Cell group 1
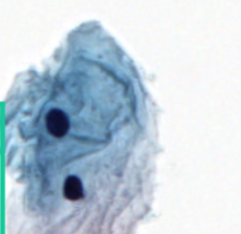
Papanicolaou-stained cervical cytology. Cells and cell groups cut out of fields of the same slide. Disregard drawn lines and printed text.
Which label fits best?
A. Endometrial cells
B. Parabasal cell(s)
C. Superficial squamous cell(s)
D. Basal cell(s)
C. Superficial squamous cell(s)
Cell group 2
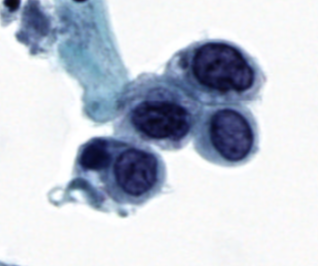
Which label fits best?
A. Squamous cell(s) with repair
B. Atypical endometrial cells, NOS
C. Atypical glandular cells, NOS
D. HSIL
D. HSIL